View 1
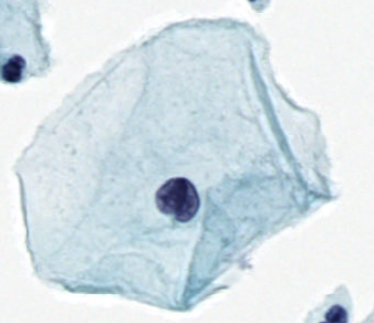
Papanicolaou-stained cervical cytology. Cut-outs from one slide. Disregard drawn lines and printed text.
Intermediate squamous cell(s).
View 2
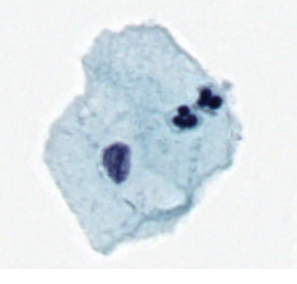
Read as intermediate squamous cell(s).
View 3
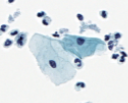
Seen here: intermediate squamous cell(s) (category: normal cellular component).